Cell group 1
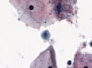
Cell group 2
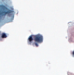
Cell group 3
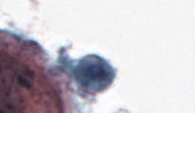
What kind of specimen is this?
Cervical cytology, Papanicolaou stain.
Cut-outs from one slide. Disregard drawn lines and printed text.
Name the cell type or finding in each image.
Cell group 1: Trichomonas vaginalis
Cell group 2: Trichomonas vaginalis
Cell group 3: Trichomonas vaginalis